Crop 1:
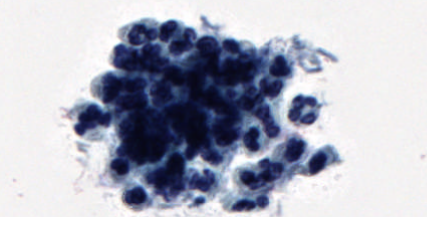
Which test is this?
Cervical cytology, Papanicolaou stain.
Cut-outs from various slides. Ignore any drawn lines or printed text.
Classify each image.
Neutrophil(s).
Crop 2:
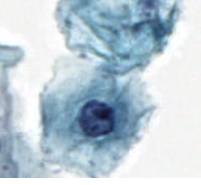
Squamous cell(s) with repair.
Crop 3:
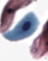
Seen here: squamous metaplasia (category: non-neoplastic finding).
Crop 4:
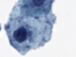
Low-grade squamous intraepithelial lesion (LSIL). Category: epithelial cell abnormality, squamous.
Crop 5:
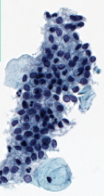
Endocervical cell(s). Category: normal cellular component.
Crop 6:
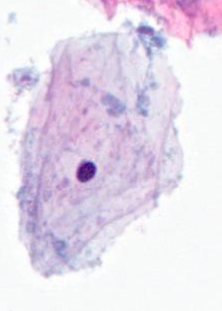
Read as superficial squamous cell(s).